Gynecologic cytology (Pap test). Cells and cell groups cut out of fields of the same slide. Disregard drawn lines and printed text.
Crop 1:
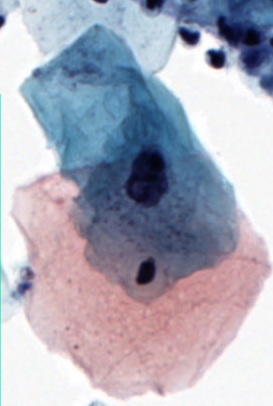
{"finding": "LSIL", "category": "epithelial cell abnormality, squamous"}
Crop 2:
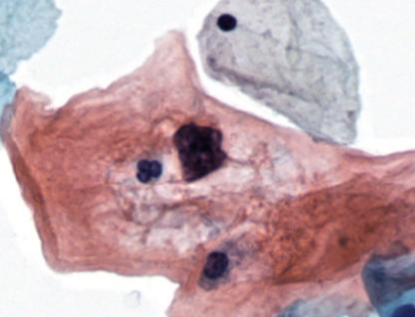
{"finding": "LSIL", "category": "epithelial cell abnormality, squamous"}
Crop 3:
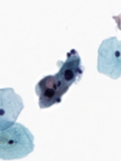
{"finding": "LSIL", "category": "epithelial cell abnormality, squamous"}
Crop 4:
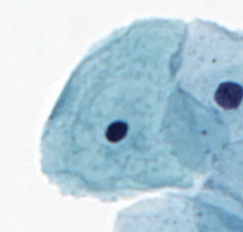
{"finding": "superficial squamous cell(s)", "category": "normal cellular component"}